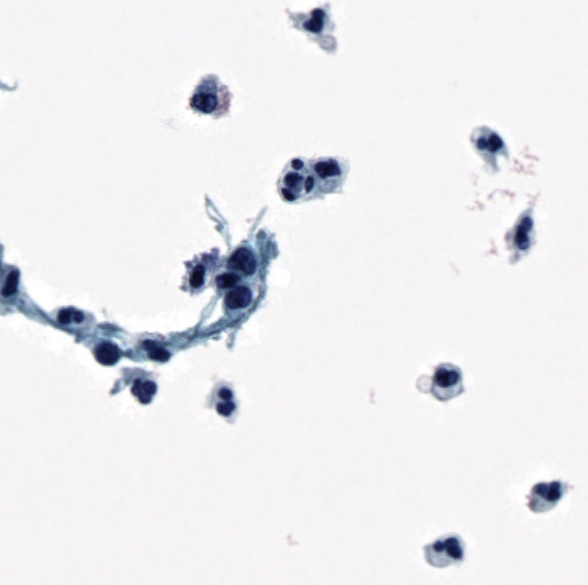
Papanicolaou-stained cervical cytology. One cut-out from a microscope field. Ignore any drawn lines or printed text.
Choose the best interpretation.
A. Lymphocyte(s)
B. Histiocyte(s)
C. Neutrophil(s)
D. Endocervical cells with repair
C. Neutrophil(s)